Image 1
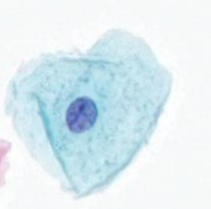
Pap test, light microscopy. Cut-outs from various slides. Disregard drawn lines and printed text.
Read as intermediate squamous cell(s).
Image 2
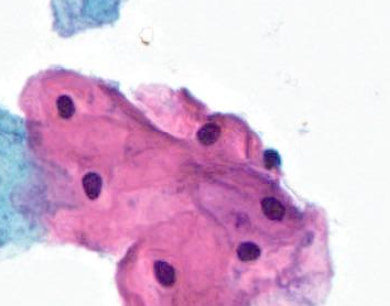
Superficial squamous cell(s).
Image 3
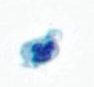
Polymorphonuclear neutrophil(s).
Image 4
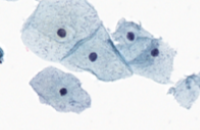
This shows intermediate squamous cell(s).
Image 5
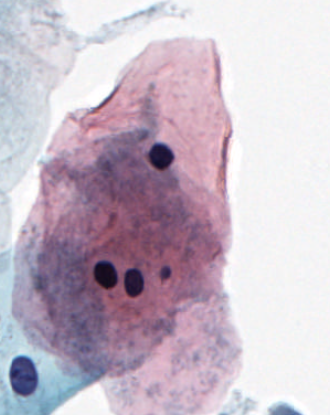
Superficial squamous cell(s). Category: normal cellular component.
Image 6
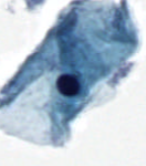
The finding here is intermediate squamous cell(s).